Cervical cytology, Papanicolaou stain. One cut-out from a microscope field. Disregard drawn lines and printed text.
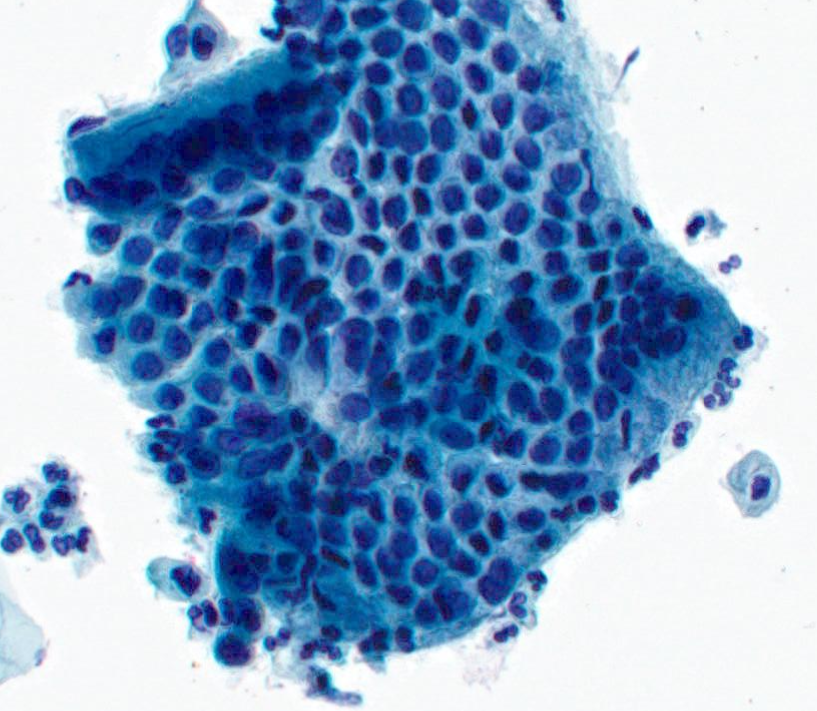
Endocervical glandular cell(s).